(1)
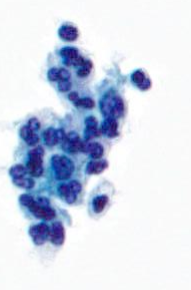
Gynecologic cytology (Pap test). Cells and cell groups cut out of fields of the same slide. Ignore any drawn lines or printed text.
The finding here is polymorphonuclear neutrophil(s).
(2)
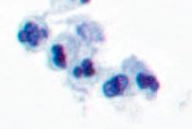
Polymorphonuclear neutrophil(s).
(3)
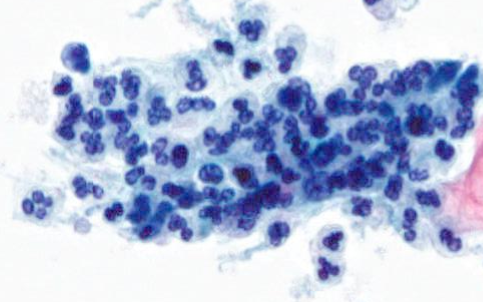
Interpretation: polymorphonuclear neutrophil(s).
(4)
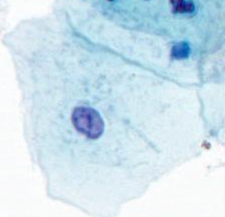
Intermediate squamous cell(s).
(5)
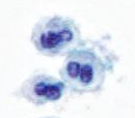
Polymorphonuclear neutrophil(s).